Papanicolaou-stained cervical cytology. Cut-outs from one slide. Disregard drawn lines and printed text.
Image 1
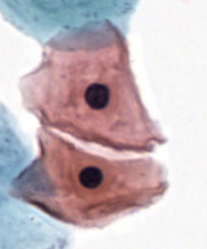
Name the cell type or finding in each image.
Read as superficial squamous cell(s).
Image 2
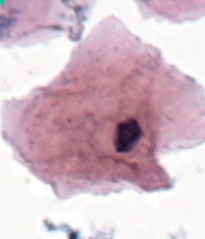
Read as superficial squamous cell(s).
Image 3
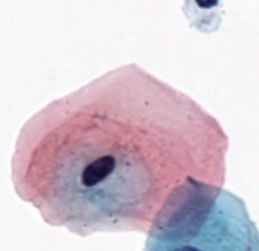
Superficial squamous cell(s).
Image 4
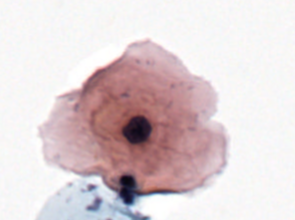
ASC-US.
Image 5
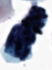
The finding here is endocervical cell(s).